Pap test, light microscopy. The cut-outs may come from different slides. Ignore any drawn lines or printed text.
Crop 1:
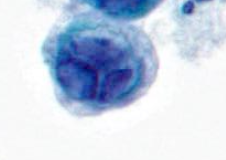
Read as HSV-infected cell(s).
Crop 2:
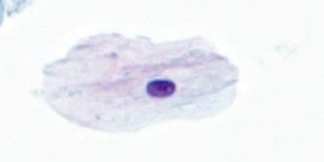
The finding here is superficial squamous cell(s).